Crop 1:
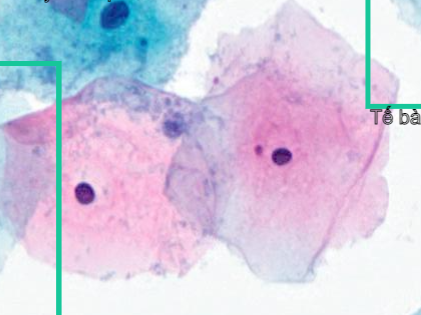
Cervical Pap test under the microscope.
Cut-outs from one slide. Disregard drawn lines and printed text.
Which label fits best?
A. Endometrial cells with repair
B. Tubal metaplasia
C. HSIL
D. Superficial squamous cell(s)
D. Superficial squamous cell(s)
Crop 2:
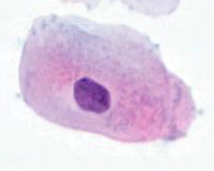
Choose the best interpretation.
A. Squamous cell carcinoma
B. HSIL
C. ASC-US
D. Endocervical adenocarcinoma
C. ASC-US
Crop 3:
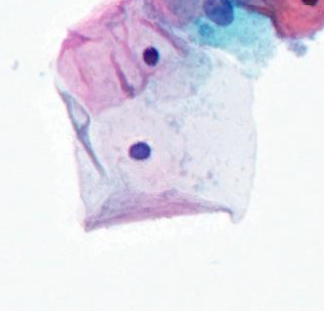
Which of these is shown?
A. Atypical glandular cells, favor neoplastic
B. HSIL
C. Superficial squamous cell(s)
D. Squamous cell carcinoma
C. Superficial squamous cell(s)